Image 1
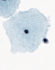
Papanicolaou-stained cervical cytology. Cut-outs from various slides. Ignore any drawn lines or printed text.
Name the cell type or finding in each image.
Read as superficial squamous cell(s).
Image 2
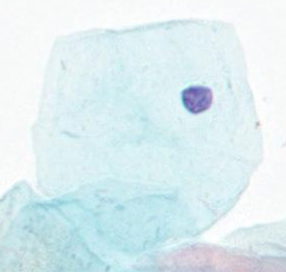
Seen here: intermediate squamous cell(s) (category: normal cellular component).
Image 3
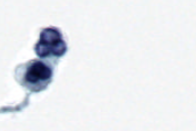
Read as polymorphonuclear neutrophil(s).
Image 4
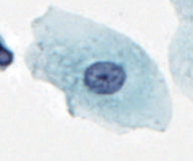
Intermediate squamous cell(s). Category: normal cellular component.